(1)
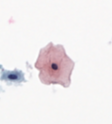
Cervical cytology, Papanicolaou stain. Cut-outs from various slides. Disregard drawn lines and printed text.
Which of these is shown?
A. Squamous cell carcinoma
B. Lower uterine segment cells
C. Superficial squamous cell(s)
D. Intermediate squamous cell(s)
C. Superficial squamous cell(s)
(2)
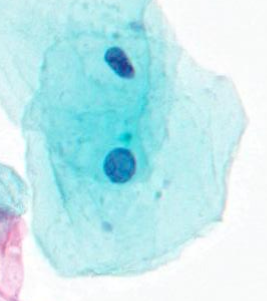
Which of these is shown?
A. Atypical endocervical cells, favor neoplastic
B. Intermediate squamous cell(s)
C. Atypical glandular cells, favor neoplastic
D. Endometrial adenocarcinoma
B. Intermediate squamous cell(s)
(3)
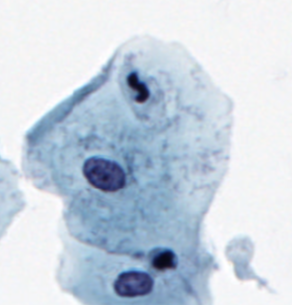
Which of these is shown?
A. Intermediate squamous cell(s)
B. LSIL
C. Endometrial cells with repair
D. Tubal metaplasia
A. Intermediate squamous cell(s)